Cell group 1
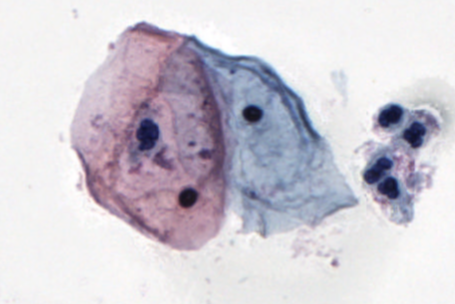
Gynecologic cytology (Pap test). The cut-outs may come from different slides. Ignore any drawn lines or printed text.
This shows superficial squamous cell(s).
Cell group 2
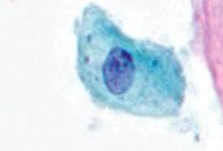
Seen here: ASC-US (category: epithelial cell abnormality, squamous).
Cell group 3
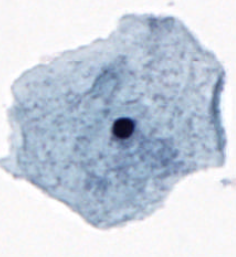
Superficial squamous cell(s). Category: normal cellular component.
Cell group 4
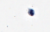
Polymorphonuclear neutrophil(s).
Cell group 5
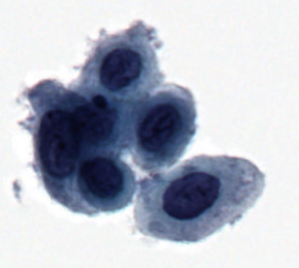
The finding here is atypical squamous cells, cannot exclude HSIL (ASC-H).